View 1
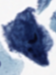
Gynecologic cytology (Pap test).
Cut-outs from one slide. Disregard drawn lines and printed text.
{"finding": "Gardnerella vaginalis", "category": "organism"}
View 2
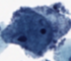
{"finding": "Gardnerella vaginalis", "category": "organism"}
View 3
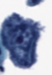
{"finding": "Gardnerella vaginalis", "category": "organism"}
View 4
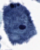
{"finding": "Gardnerella vaginalis", "category": "organism"}